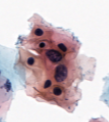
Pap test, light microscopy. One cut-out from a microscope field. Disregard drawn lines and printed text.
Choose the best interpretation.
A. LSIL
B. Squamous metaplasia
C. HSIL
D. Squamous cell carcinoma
A. LSIL